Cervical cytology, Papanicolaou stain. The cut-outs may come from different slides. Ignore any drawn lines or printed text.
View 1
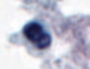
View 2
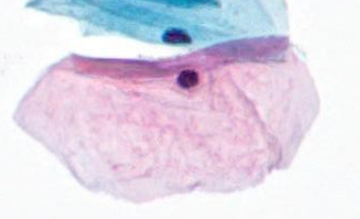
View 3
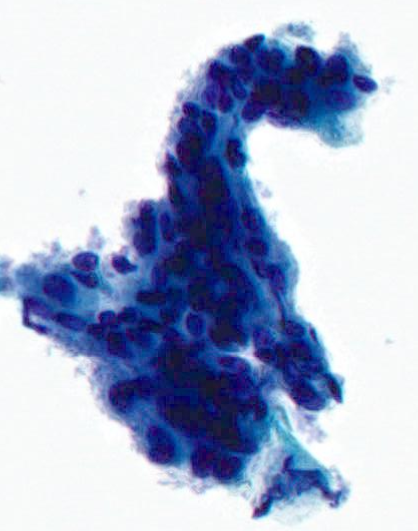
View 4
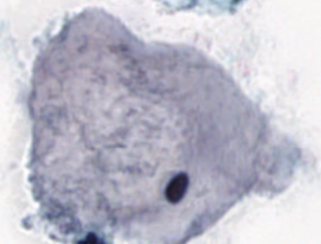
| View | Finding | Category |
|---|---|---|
| 1 | neutrophil(s) | - |
| 2 | superficial squamous cell(s) | normal cellular component |
| 3 | endocervical cell(s) | normal cellular component |
| 4 | superficial squamous cell(s) | normal cellular component |